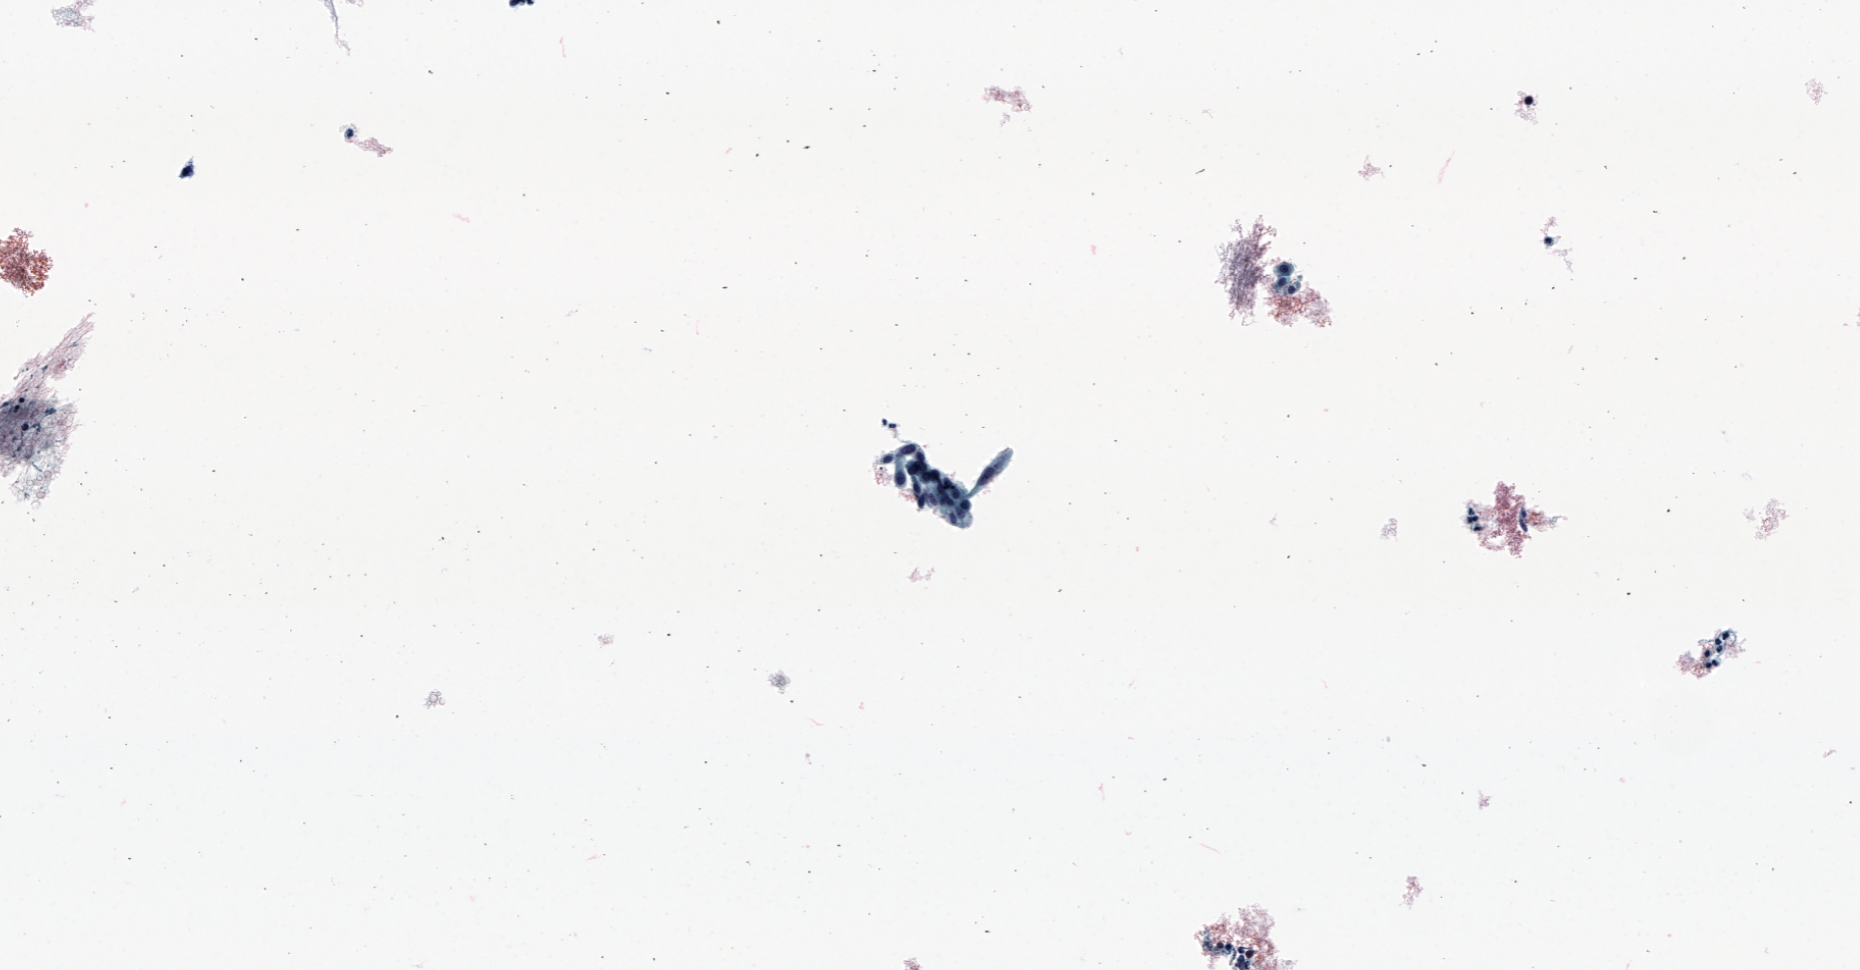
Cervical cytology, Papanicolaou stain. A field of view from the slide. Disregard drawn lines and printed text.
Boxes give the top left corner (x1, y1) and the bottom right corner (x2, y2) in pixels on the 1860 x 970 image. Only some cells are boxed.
- x1=821, y1=389, x2=1057, y2=595: HSIL
- x1=1250, y1=234, x2=1332, y2=318: squamous metaplasia